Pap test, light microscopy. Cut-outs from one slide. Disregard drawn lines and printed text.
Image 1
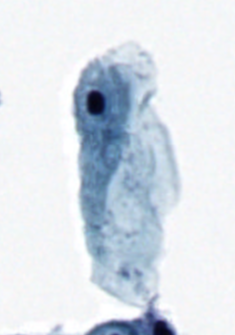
Superficial squamous cell(s). Category: normal cellular component.
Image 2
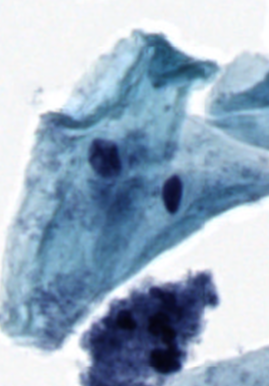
Seen here: intermediate squamous cell(s) (category: normal cellular component).
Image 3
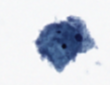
Seen here: shift in flora suggestive of bacterial vaginosis (category: organism).
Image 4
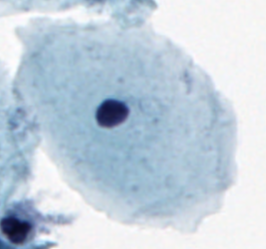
Interpretation: intermediate squamous cell(s).
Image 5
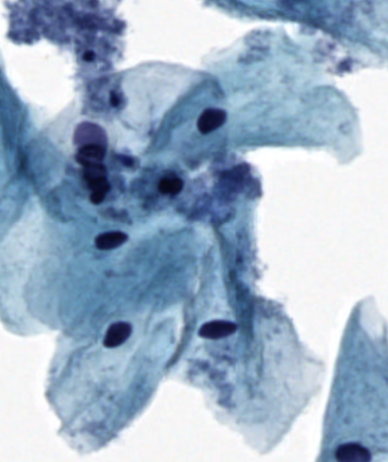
Seen here: superficial squamous cell(s) (category: normal cellular component).
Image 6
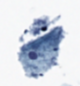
Shift in flora suggestive of bacterial vaginosis.